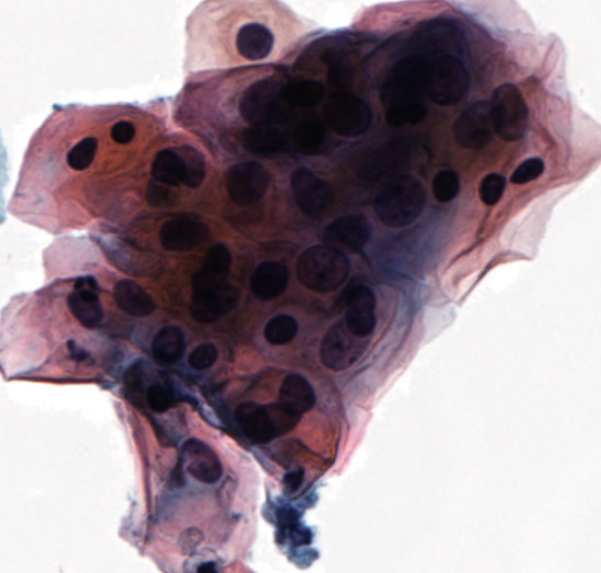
Papanicolaou-stained cervical cytology.
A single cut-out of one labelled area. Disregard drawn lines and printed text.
This shows LSIL.